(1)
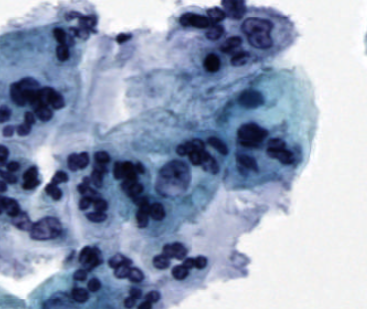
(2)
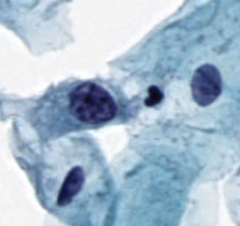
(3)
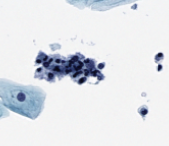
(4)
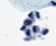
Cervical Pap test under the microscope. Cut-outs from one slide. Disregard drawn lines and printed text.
Image 1: neutrophil(s)
Image 2: squamous metaplasia
Image 3: neutrophil(s)
Image 4: neutrophil(s)